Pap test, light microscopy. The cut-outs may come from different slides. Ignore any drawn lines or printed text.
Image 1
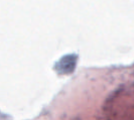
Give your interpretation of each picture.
This shows Trichomonas vaginalis.
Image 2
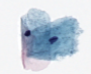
The finding here is shift in flora suggestive of bacterial vaginosis.
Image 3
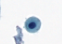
Parabasal cell(s).
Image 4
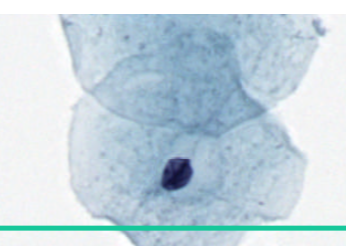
Interpretation: intermediate squamous cell(s).